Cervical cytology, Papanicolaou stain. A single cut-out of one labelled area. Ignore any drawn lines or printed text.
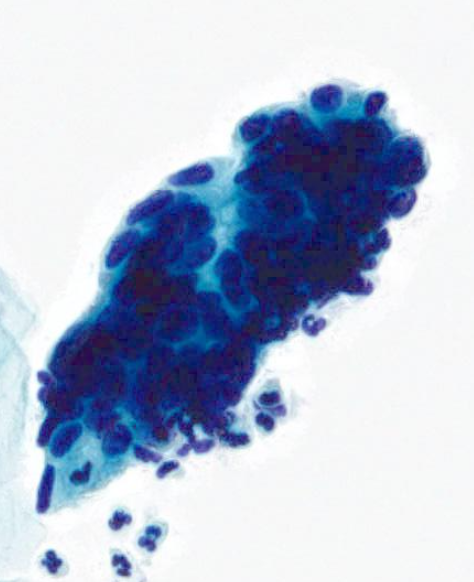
{"finding": "adenocarcinoma in situ", "category": "epithelial cell abnormality, glandular"}